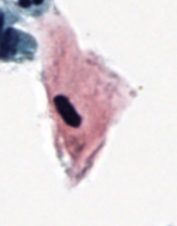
Gynecologic cytology (Pap test).
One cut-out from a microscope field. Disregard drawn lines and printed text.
Read as superficial squamous cell(s).